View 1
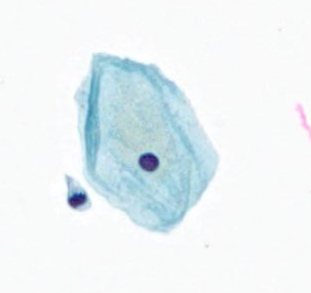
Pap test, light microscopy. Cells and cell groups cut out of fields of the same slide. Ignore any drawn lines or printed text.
Finding: superficial squamous cell(s)
Category: normal cellular component
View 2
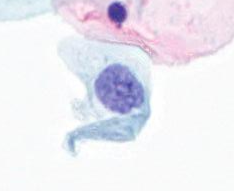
Finding: LSIL
Category: epithelial cell abnormality, squamous
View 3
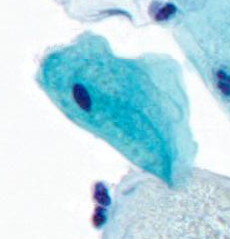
Finding: superficial squamous cell(s)
Category: normal cellular component
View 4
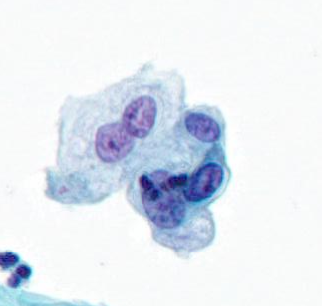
Finding: LSIL
Category: epithelial cell abnormality, squamous
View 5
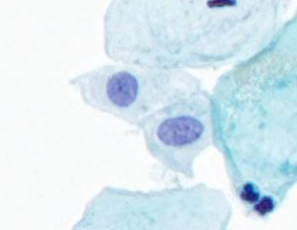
Finding: ASC-US
Category: epithelial cell abnormality, squamous